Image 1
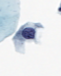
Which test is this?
Gynecologic cytology (Pap test).
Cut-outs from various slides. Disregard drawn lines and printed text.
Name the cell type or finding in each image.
Interpretation: ASC-US.
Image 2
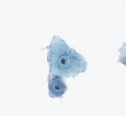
The finding here is squamous cell(s) with a perinuclear halo.
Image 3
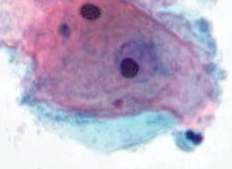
Seen here: superficial squamous cell(s) (category: normal cellular component).
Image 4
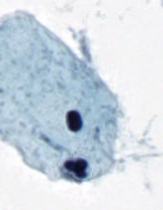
The finding here is superficial squamous cell(s).